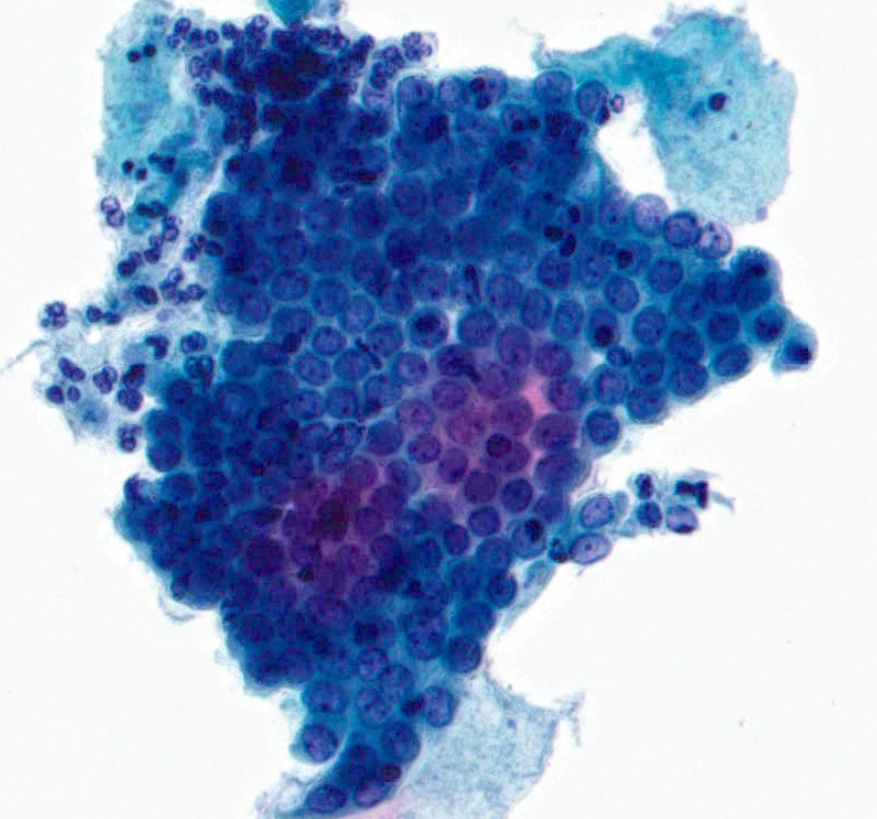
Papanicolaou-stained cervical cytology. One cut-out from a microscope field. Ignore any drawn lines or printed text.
Seen here: endocervical cell(s) (category: normal cellular component).